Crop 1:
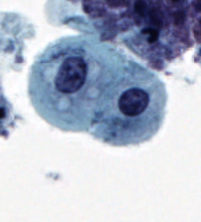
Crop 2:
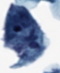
Pap test, light microscopy.
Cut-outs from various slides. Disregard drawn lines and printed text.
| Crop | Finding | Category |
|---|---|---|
| 1 | parabasal cell(s) | normal cellular component |
| 2 | Gardnerella vaginalis (shift in flora suggestive of bacterial vaginosis) | organism |